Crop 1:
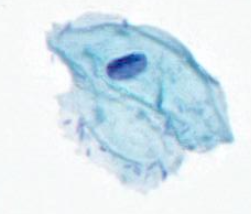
Cervical cytology, Papanicolaou stain.
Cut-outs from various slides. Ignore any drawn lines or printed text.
{"finding": "intermediate squamous cell(s)", "category": "normal cellular component"}
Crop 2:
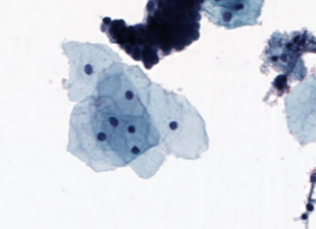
{"finding": "intermediate squamous cell(s)", "category": "normal cellular component"}
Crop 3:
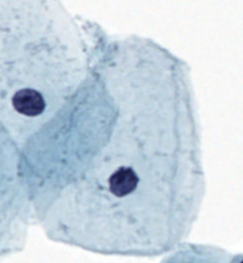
{"finding": "intermediate squamous cell(s)", "category": "normal cellular component"}
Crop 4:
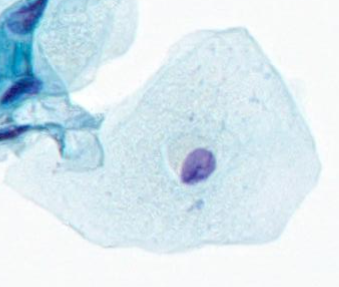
{"finding": "ASC-US", "category": "epithelial cell abnormality, squamous"}
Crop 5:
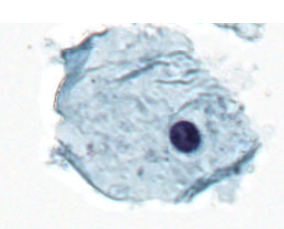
{"finding": "intermediate squamous cell(s)", "category": "normal cellular component"}